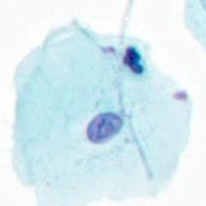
Cervical Pap test under the microscope.
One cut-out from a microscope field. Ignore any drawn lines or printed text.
Read as superficial squamous cell(s).